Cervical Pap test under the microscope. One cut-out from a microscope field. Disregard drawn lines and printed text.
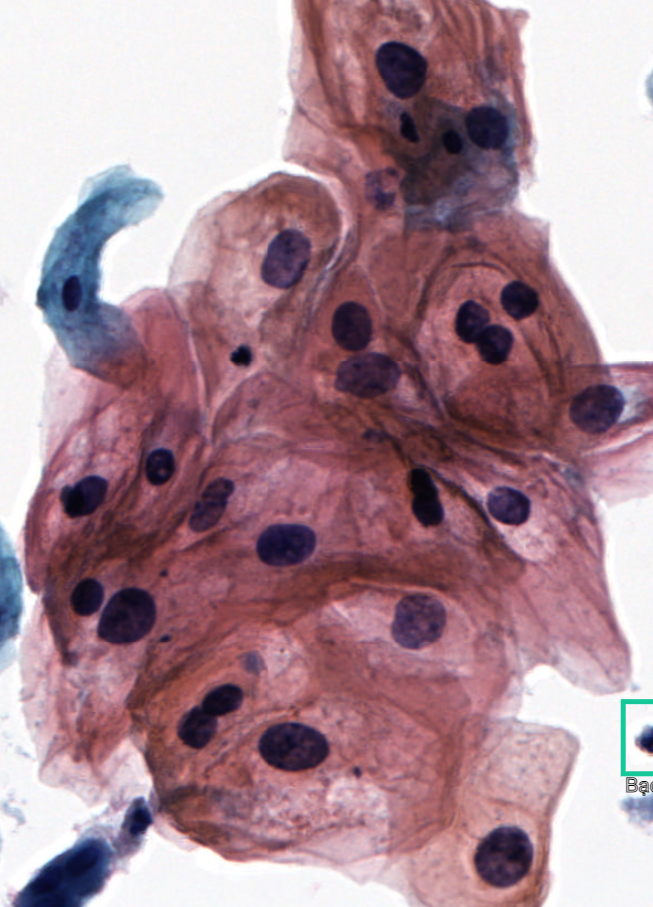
This shows low-grade squamous intraepithelial lesion (LSIL).